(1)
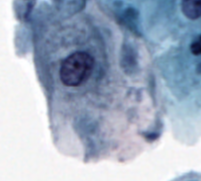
Papanicolaou-stained cervical cytology.
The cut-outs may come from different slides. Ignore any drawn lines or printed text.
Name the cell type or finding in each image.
Intermediate squamous cell(s). Category: normal cellular component.
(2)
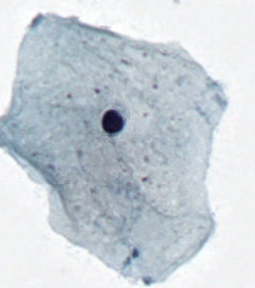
The finding here is superficial squamous cell(s).
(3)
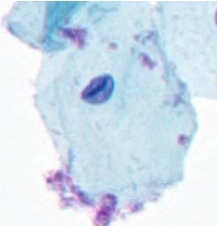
Read as intermediate squamous cell(s).
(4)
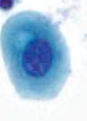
This shows parabasal cell(s).
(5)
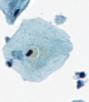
Interpretation: intermediate squamous cell(s).
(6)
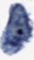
The finding here is Gardnerella vaginalis (shift in flora suggestive of bacterial vaginosis).
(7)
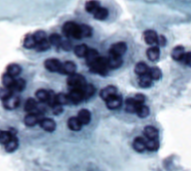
High-grade squamous intraepithelial lesion (HSIL). Category: epithelial cell abnormality, squamous.
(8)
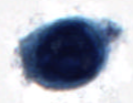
Read as atypical squamous cells, cannot exclude HSIL (ASC-H).